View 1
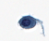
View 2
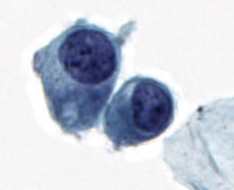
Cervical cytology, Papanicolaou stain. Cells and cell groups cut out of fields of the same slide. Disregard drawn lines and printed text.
View 1: squamous metaplasia
View 2: HSIL